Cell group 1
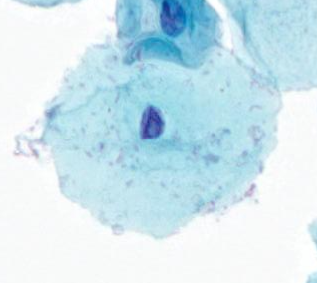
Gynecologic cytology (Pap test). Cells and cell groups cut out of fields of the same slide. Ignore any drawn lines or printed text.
Seen here: intermediate squamous cell(s) (category: normal cellular component).
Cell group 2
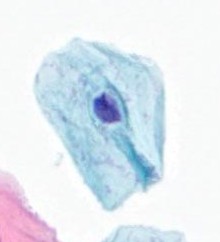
The finding here is intermediate squamous cell(s).
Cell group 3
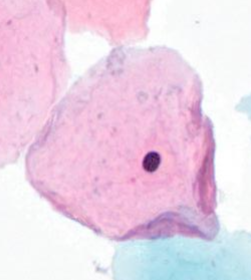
This shows superficial squamous cell(s).
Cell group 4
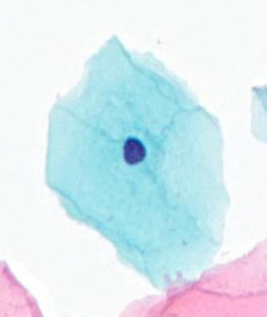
Superficial squamous cell(s).